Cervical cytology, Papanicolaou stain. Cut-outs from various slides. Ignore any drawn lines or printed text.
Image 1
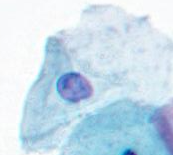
Finding: intermediate squamous cell(s)
Category: normal cellular component
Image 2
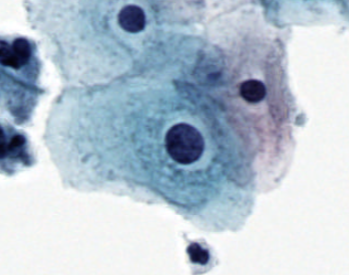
Finding: intermediate squamous cell(s)
Category: normal cellular component
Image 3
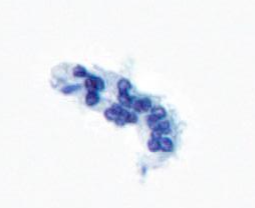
Finding: polymorphonuclear neutrophil(s)
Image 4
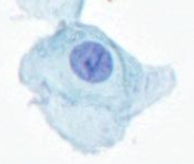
Finding: intermediate squamous cell(s)
Category: normal cellular component
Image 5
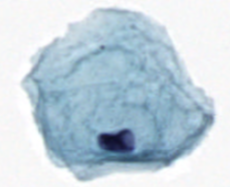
Finding: superficial squamous cell(s)
Category: normal cellular component